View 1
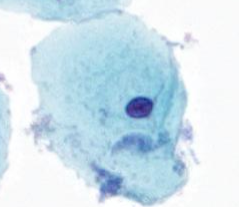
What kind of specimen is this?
Gynecologic cytology (Pap test).
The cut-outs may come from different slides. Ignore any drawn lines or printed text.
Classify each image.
Read as superficial squamous cell(s).
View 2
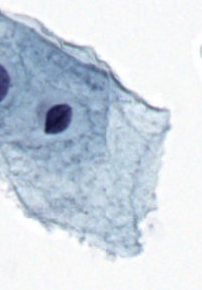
The finding here is superficial squamous cell(s).
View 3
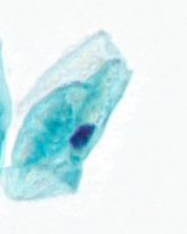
The finding here is intermediate squamous cell(s).
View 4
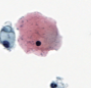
Interpretation: superficial squamous cell(s).
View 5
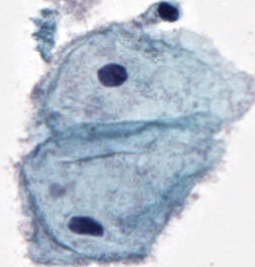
Seen here: Gardnerella vaginalis (shift in flora suggestive of bacterial vaginosis) (category: organism).
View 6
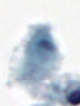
Read as Trichomonas vaginalis.
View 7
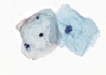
Interpretation: intermediate squamous cell(s).
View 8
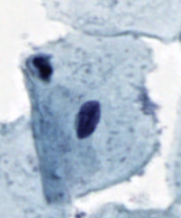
Read as superficial squamous cell(s).